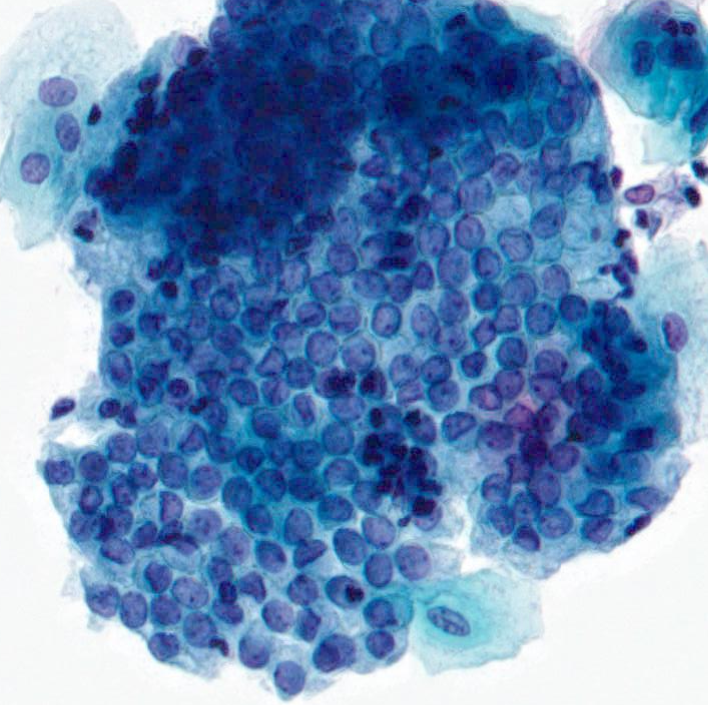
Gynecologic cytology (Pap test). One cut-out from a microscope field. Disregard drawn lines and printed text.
This shows endocervical glandular cell(s).